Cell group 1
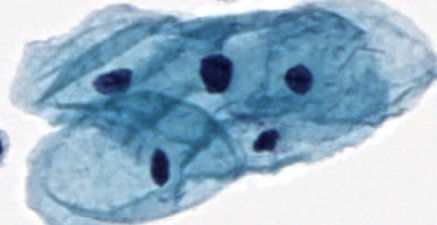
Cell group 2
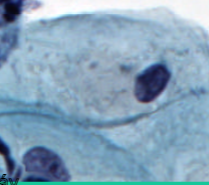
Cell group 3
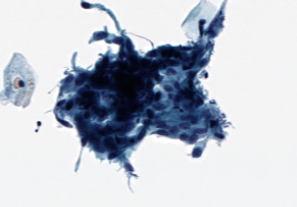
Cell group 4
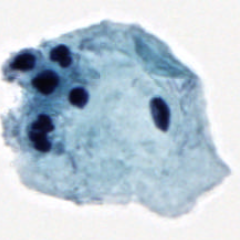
Papanicolaou-stained cervical cytology.
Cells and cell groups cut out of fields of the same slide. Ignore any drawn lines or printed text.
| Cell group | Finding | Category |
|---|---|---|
| 1 | superficial squamous cell(s) | normal cellular component |
| 2 | intermediate squamous cell(s) | normal cellular component |
| 3 | atypical squamous cells of undetermined significance (ASC-US) | epithelial cell abnormality, squamous |
| 4 | superficial squamous cell(s) | normal cellular component |